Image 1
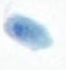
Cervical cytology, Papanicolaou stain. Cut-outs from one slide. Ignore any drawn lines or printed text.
Trichomonas vaginalis. Category: organism.
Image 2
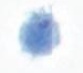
Seen here: Trichomonas vaginalis (category: organism).
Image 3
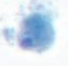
Interpretation: Trichomonas vaginalis.